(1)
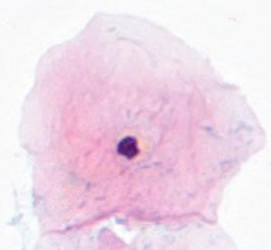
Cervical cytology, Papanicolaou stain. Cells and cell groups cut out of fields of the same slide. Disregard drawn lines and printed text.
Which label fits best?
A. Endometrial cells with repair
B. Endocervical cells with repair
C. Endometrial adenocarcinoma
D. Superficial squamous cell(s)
D. Superficial squamous cell(s)
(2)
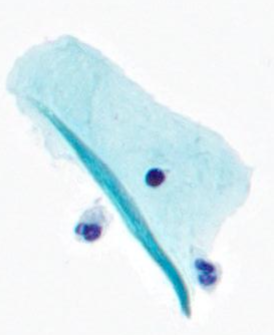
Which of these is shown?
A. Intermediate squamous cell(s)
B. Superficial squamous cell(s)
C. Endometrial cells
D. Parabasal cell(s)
B. Superficial squamous cell(s)